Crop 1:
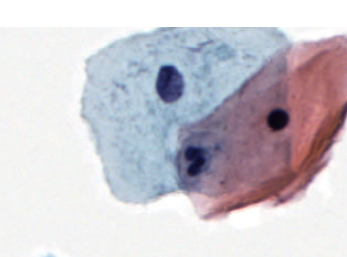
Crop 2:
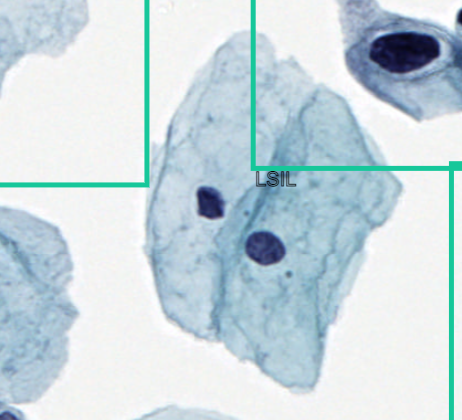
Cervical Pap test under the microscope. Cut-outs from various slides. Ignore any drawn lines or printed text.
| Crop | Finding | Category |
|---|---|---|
| 1 | intermediate squamous cell(s) | normal cellular component |
| 2 | intermediate squamous cell(s) | normal cellular component |